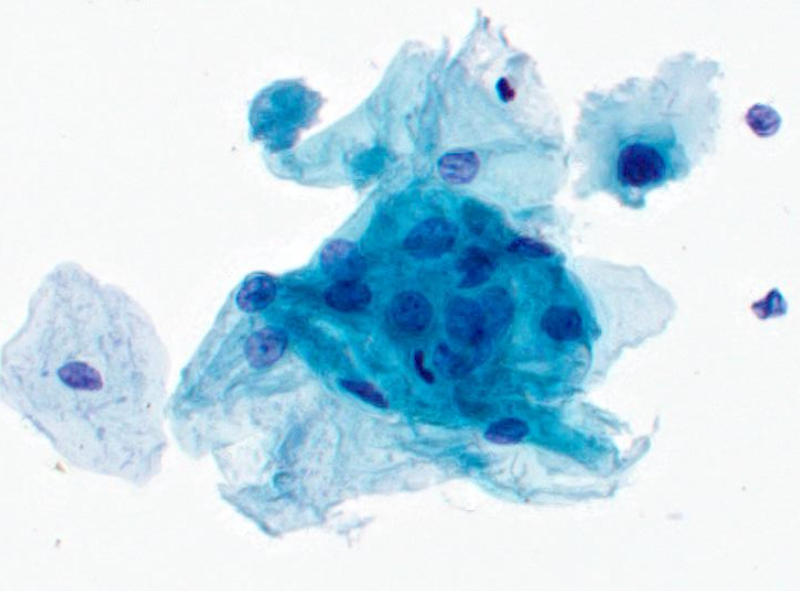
Pap test, light microscopy.
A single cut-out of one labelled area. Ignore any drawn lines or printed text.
{"finding": "intermediate squamous cell(s)", "category": "normal cellular component"}